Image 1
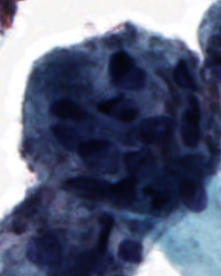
Gynecologic cytology (Pap test).
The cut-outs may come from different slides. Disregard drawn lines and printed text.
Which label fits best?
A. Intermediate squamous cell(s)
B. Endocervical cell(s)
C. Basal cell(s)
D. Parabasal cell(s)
B. Endocervical cell(s)
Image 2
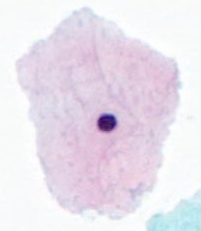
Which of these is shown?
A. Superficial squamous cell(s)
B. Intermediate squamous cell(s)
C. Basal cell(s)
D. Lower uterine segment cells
A. Superficial squamous cell(s)
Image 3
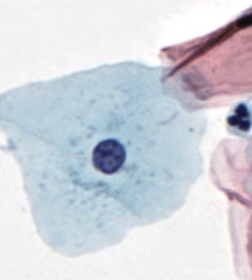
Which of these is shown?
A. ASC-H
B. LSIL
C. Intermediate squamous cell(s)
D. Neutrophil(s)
C. Intermediate squamous cell(s)